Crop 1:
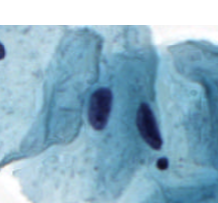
Gynecologic cytology (Pap test).
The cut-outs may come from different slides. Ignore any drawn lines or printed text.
Interpretation: intermediate squamous cell(s).
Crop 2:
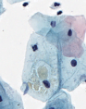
Interpretation: superficial squamous cell(s).
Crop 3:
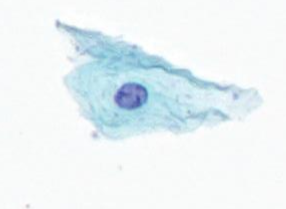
This shows intermediate squamous cell(s).
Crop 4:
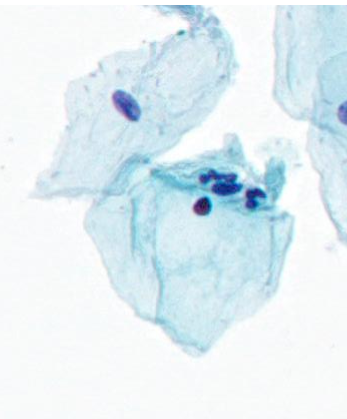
Intermediate squamous cell(s).
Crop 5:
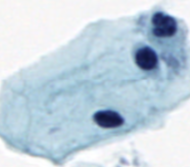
Seen here: superficial squamous cell(s) (category: normal cellular component).